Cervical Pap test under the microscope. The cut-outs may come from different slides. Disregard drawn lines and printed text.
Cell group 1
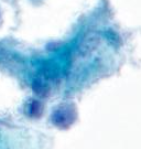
{"finding": "Trichomonas vaginalis", "category": "organism"}
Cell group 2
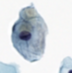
{"finding": "intermediate squamous cell(s)", "category": "normal cellular component"}
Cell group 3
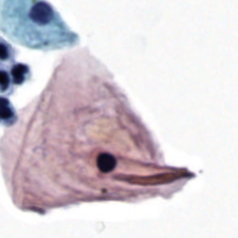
{"finding": "superficial squamous cell(s)", "category": "normal cellular component"}
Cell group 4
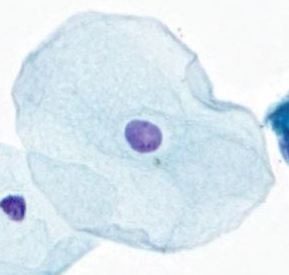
{"finding": "intermediate squamous cell(s)", "category": "normal cellular component"}
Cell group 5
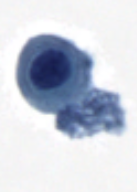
{"finding": "parabasal cell(s)", "category": "normal cellular component"}
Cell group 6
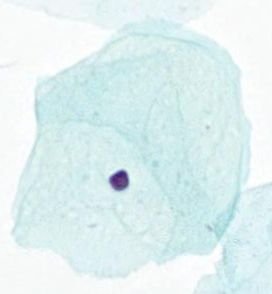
{"finding": "superficial squamous cell(s)", "category": "normal cellular component"}
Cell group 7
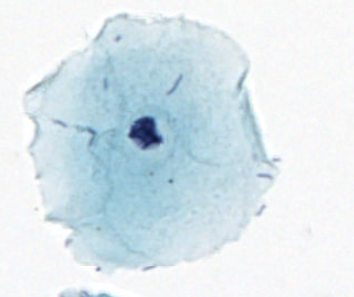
{"finding": "superficial squamous cell(s)", "category": "normal cellular component"}
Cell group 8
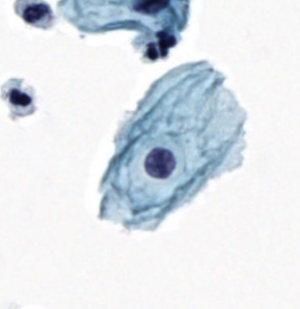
{"finding": "intermediate squamous cell(s)", "category": "normal cellular component"}